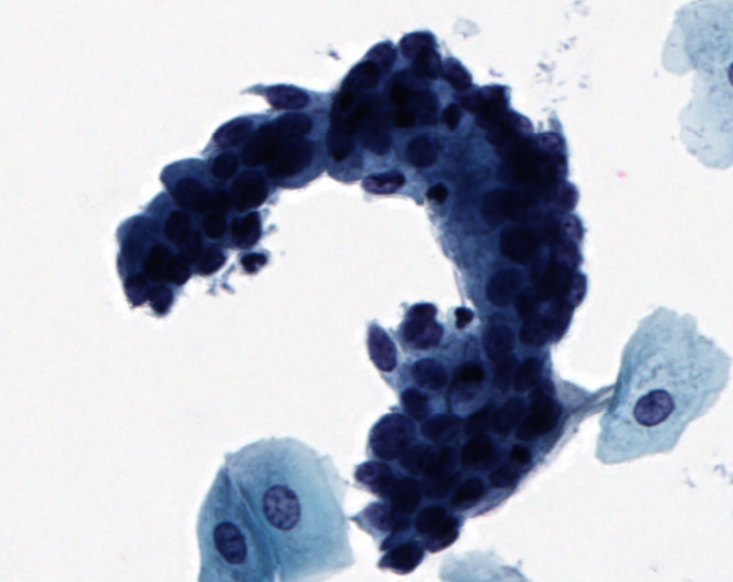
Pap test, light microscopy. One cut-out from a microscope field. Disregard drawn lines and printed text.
{"finding": "endocervical cell(s)", "category": "normal cellular component"}